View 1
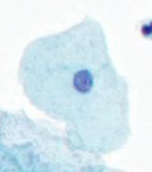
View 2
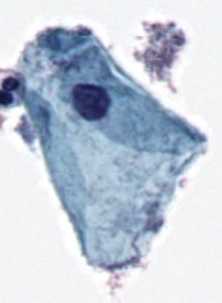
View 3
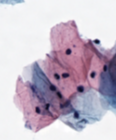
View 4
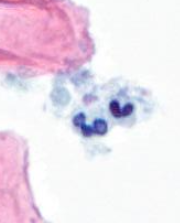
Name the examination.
Cervical Pap test under the microscope.
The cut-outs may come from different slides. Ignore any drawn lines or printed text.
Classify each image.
View 1: intermediate squamous cell(s)
View 2: intermediate squamous cell(s)
View 3: superficial squamous cell(s)
View 4: polymorphonuclear neutrophil(s)